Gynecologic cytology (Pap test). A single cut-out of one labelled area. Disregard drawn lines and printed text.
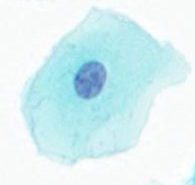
Seen here: intermediate squamous cell(s) (category: normal cellular component).